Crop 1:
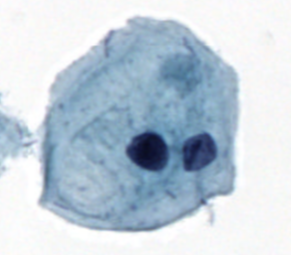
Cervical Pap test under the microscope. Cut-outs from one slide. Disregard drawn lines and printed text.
Intermediate squamous cell(s). Category: normal cellular component.
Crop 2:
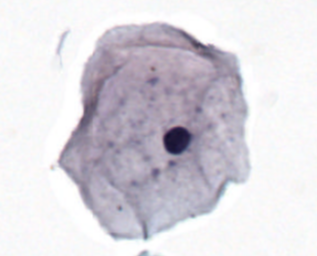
This shows superficial squamous cell(s).
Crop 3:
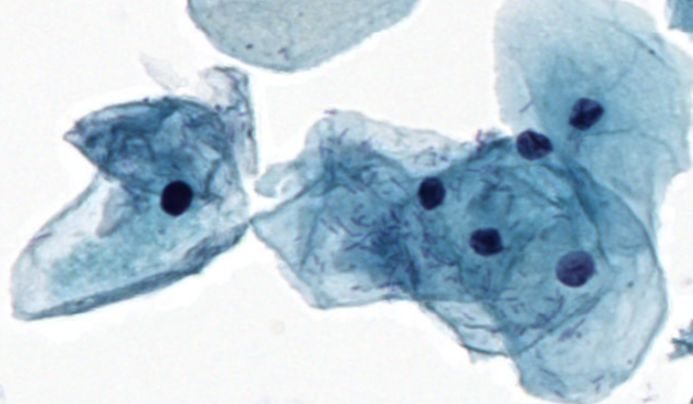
Intermediate squamous cell(s). Category: normal cellular component.
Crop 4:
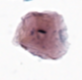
Superficial squamous cell(s).
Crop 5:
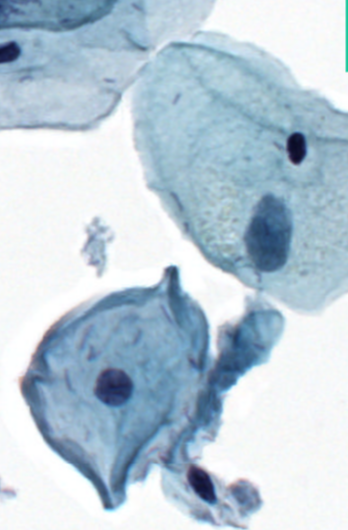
Intermediate squamous cell(s). Category: normal cellular component.
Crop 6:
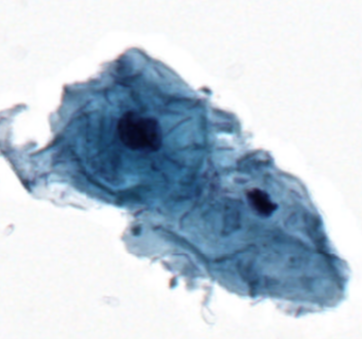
This shows intermediate squamous cell(s).